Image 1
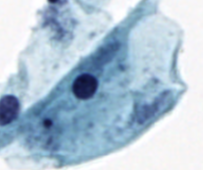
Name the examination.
Gynecologic cytology (Pap test).
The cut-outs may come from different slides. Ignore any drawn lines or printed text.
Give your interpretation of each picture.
Seen here: superficial squamous cell(s) (category: normal cellular component).
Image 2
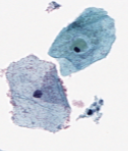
Interpretation: intermediate squamous cell(s).
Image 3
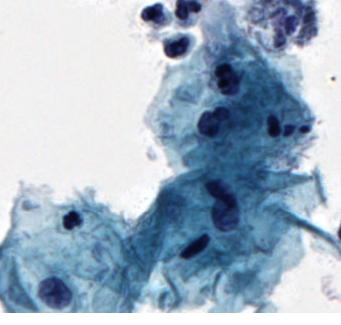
This shows intermediate squamous cell(s).
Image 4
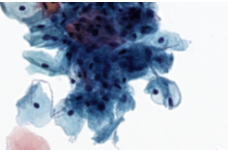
Read as Candida spp.
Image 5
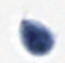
Trichomonas vaginalis.